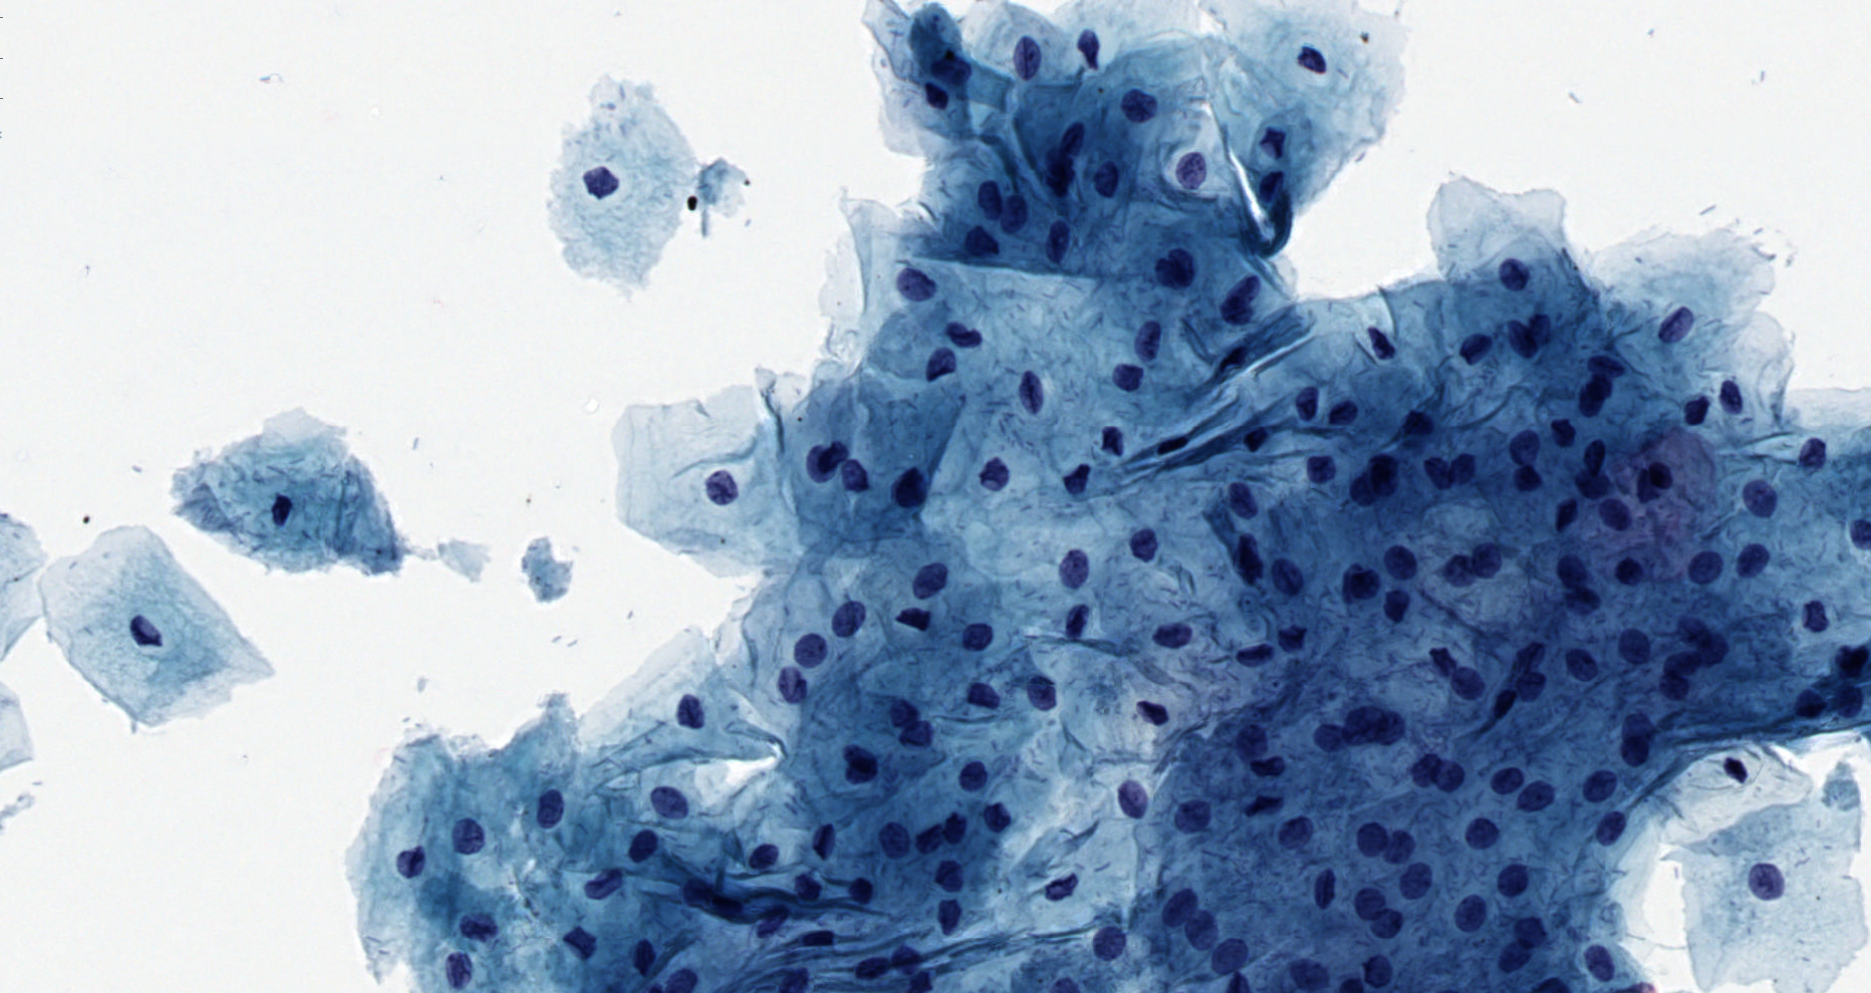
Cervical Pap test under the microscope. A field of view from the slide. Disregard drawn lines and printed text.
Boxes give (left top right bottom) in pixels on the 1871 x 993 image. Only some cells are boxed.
Superficial squamous cell(s) at (24 484 293 756)
Intermediate squamous cell(s) at (593 347 968 616)